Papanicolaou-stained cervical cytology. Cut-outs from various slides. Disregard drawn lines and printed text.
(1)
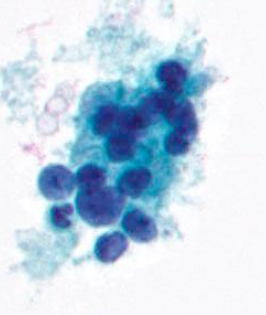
Finding: atypical glandular cells, favor neoplastic
Category: epithelial cell abnormality, glandular
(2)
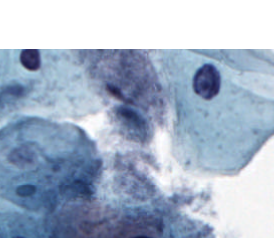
Finding: Trichomonas vaginalis
Category: organism
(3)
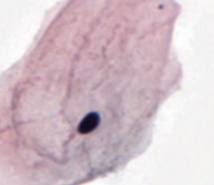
Finding: superficial squamous cell(s)
Category: normal cellular component
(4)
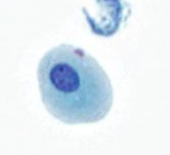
Finding: squamous metaplasia
Category: non-neoplastic finding
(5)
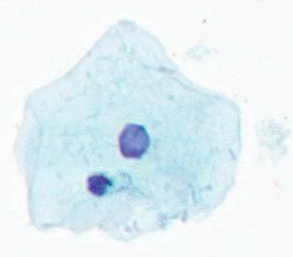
Finding: intermediate squamous cell(s)
Category: normal cellular component